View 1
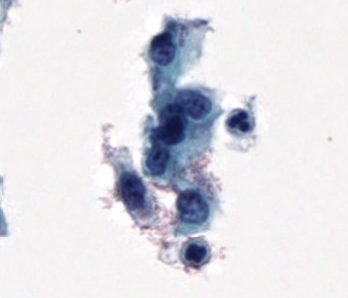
Cervical cytology, Papanicolaou stain.
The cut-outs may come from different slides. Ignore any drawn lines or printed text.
Read as high-grade squamous intraepithelial lesion (HSIL).
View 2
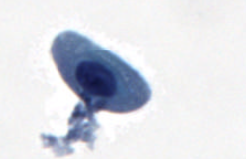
Read as parabasal cell(s).
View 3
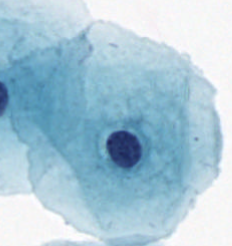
This shows intermediate squamous cell(s).